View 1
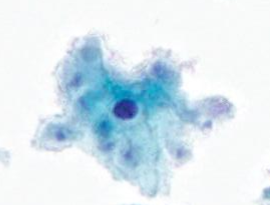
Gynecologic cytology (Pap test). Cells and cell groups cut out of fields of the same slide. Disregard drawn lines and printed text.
Interpretation: Trichomonas vaginalis.
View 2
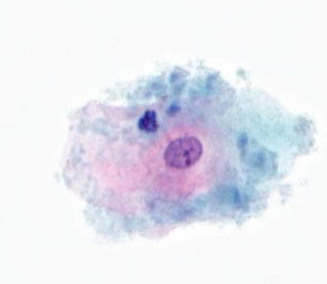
Seen here: Trichomonas vaginalis (category: organism).
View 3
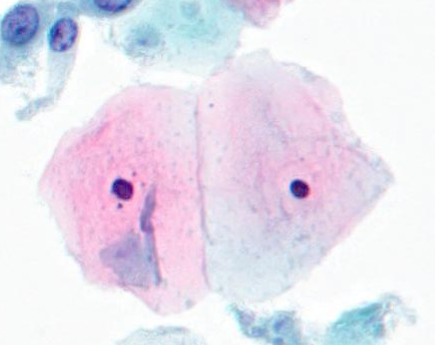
Read as Trichomonas vaginalis.